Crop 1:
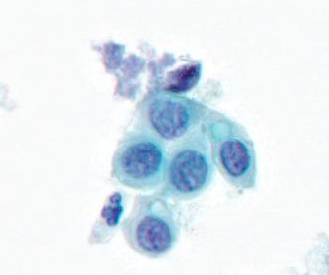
Pap test, light microscopy.
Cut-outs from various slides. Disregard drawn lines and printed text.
Finding: squamous metaplasia
Category: non-neoplastic finding
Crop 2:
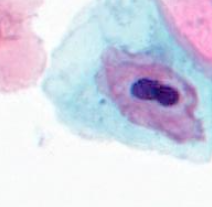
Finding: atypical squamous cells of undetermined significance (ASC-US)
Category: epithelial cell abnormality, squamous
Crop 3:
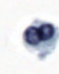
Finding: neutrophil(s)
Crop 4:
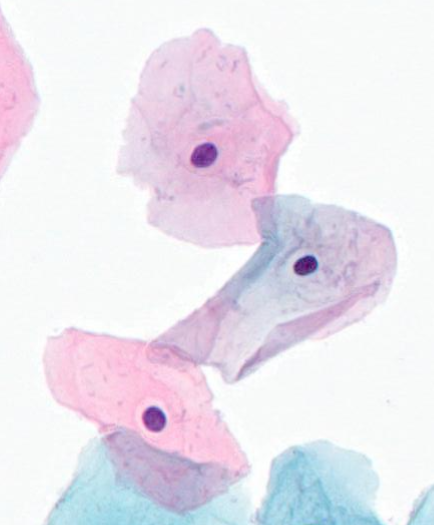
Finding: superficial squamous cell(s)
Category: normal cellular component